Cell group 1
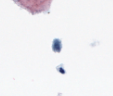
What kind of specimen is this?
Gynecologic cytology (Pap test).
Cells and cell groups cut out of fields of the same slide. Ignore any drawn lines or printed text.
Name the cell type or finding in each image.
Trichomonas vaginalis.
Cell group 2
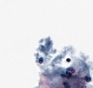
This shows Trichomonas vaginalis.
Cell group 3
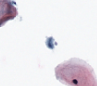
This shows Trichomonas vaginalis.
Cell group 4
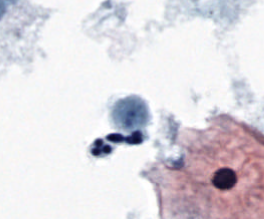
This shows Trichomonas vaginalis.